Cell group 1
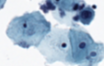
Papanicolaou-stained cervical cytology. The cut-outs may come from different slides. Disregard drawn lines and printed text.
Interpretation: intermediate squamous cell(s).
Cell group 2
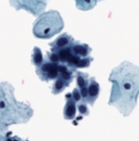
Squamous metaplasia.